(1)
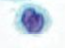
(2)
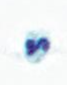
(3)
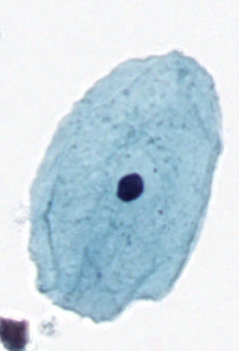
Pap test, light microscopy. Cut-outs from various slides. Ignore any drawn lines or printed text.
Image 1: neutrophil(s)
Image 2: neutrophil(s)
Image 3: intermediate squamous cell(s)